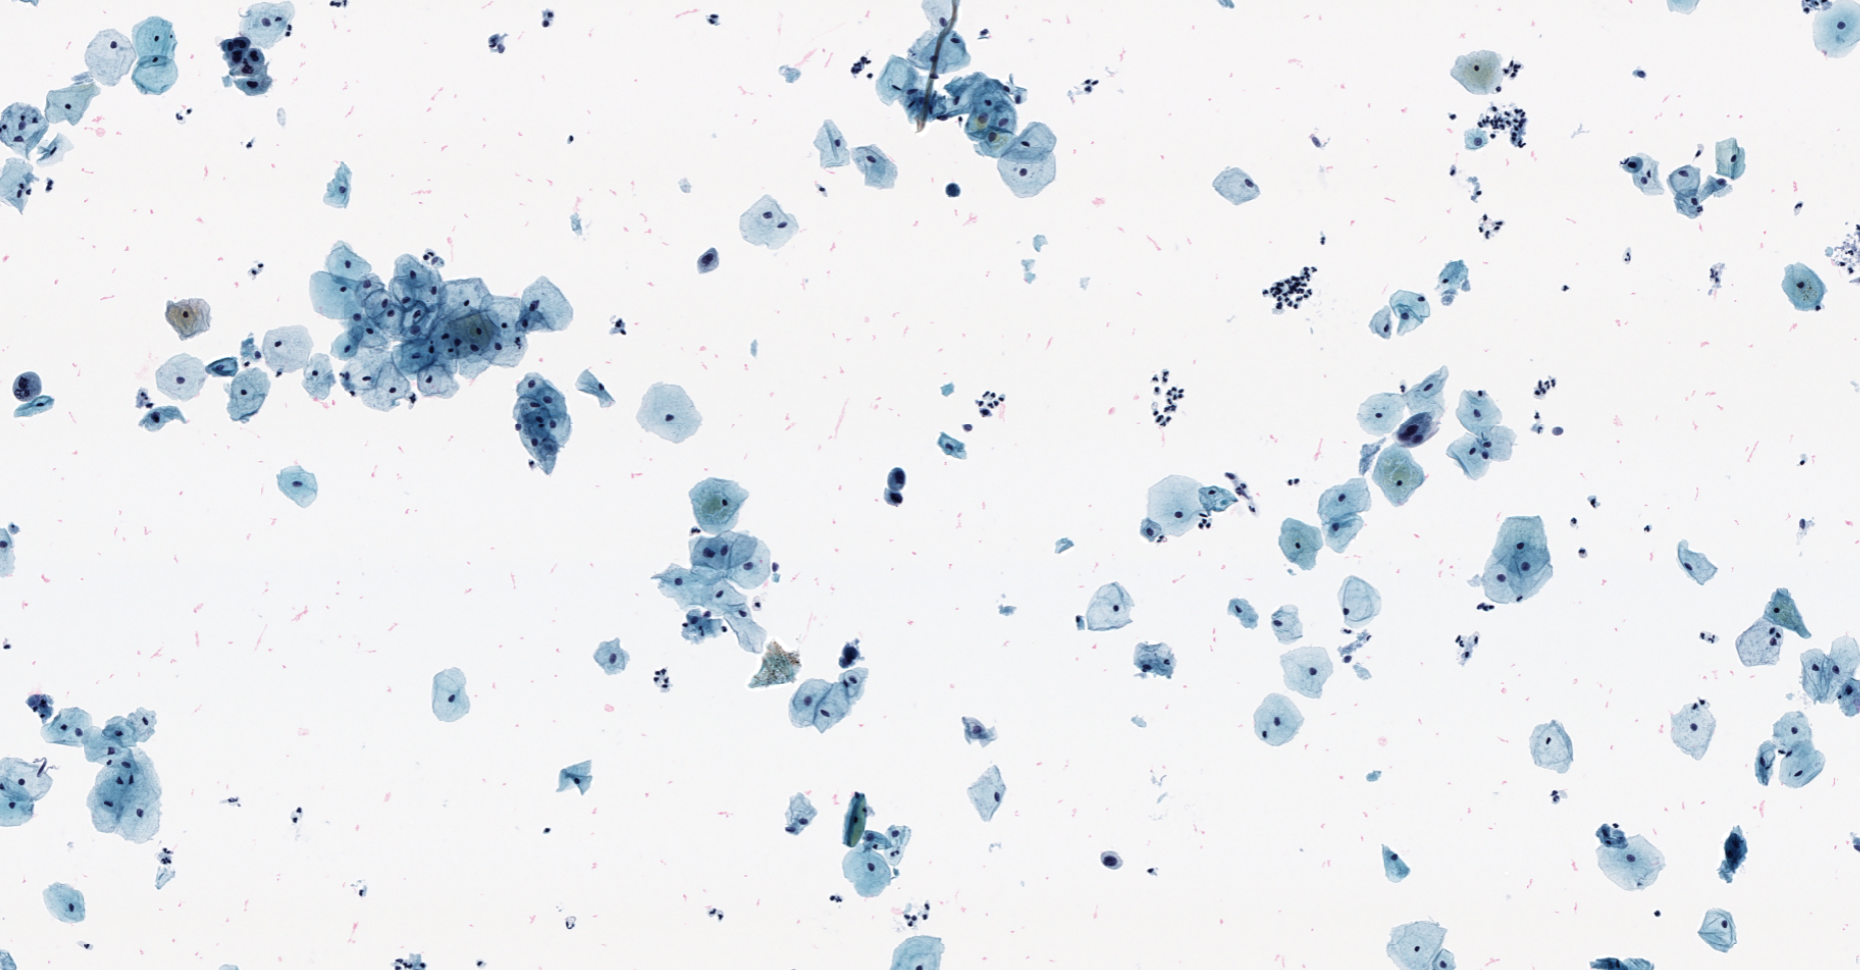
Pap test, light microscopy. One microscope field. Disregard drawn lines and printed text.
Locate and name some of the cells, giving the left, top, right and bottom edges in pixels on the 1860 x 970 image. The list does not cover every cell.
1. Pregnancy-associated change: left=684, top=476, right=759, bottom=534
2. High-grade squamous intraepithelial lesion (HSIL): left=835, top=440, right=959, bottom=543
3. LSIL: left=1388, top=407, right=1443, bottom=452